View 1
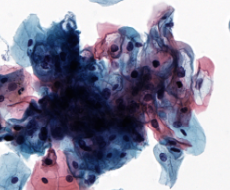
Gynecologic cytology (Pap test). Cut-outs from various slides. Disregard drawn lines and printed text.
Finding: low-grade squamous intraepithelial lesion (LSIL)
Category: epithelial cell abnormality, squamous
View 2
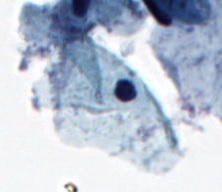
Finding: intermediate squamous cell(s)
Category: normal cellular component
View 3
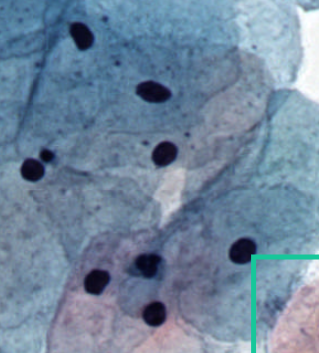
Finding: intermediate squamous cell(s)
Category: normal cellular component
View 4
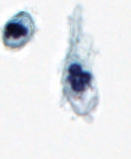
Finding: neutrophil(s)
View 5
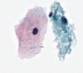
Finding: superficial squamous cell(s)
Category: normal cellular component
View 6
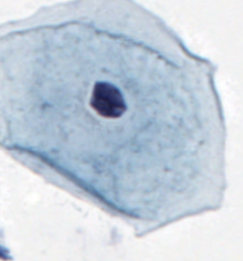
Finding: intermediate squamous cell(s)
Category: normal cellular component
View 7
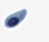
Finding: low-grade squamous intraepithelial lesion (LSIL)
Category: epithelial cell abnormality, squamous
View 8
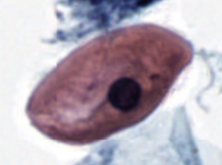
Finding: keratotic change
Category: non-neoplastic finding